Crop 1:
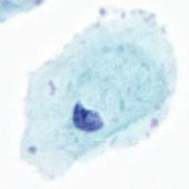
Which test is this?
Gynecologic cytology (Pap test).
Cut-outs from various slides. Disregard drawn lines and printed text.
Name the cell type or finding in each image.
The finding here is superficial squamous cell(s).
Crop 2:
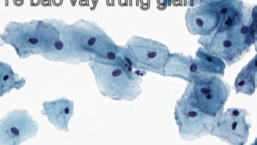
The finding here is intermediate squamous cell(s).
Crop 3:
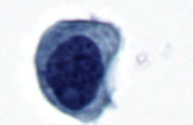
Interpretation: high-grade squamous intraepithelial lesion (HSIL).
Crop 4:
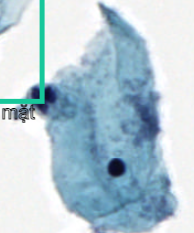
Interpretation: superficial squamous cell(s).
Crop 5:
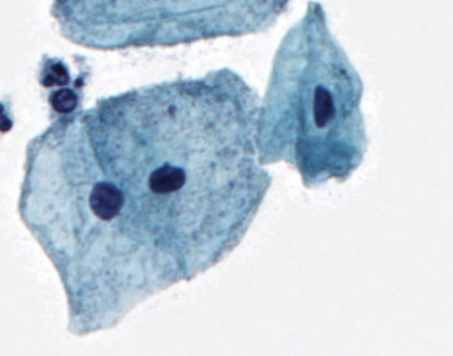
Read as intermediate squamous cell(s).
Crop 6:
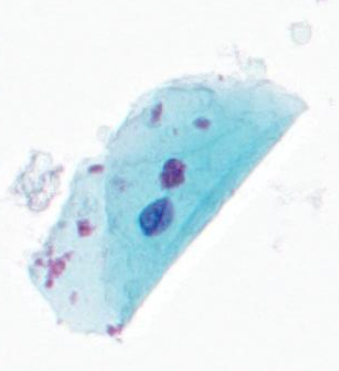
Intermediate squamous cell(s). Category: normal cellular component.
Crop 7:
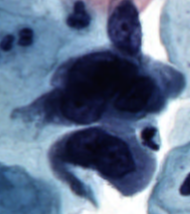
Atypical glandular cells, favor neoplastic. Category: epithelial cell abnormality, glandular.
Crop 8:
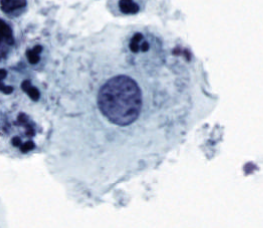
Interpretation: intermediate squamous cell(s).